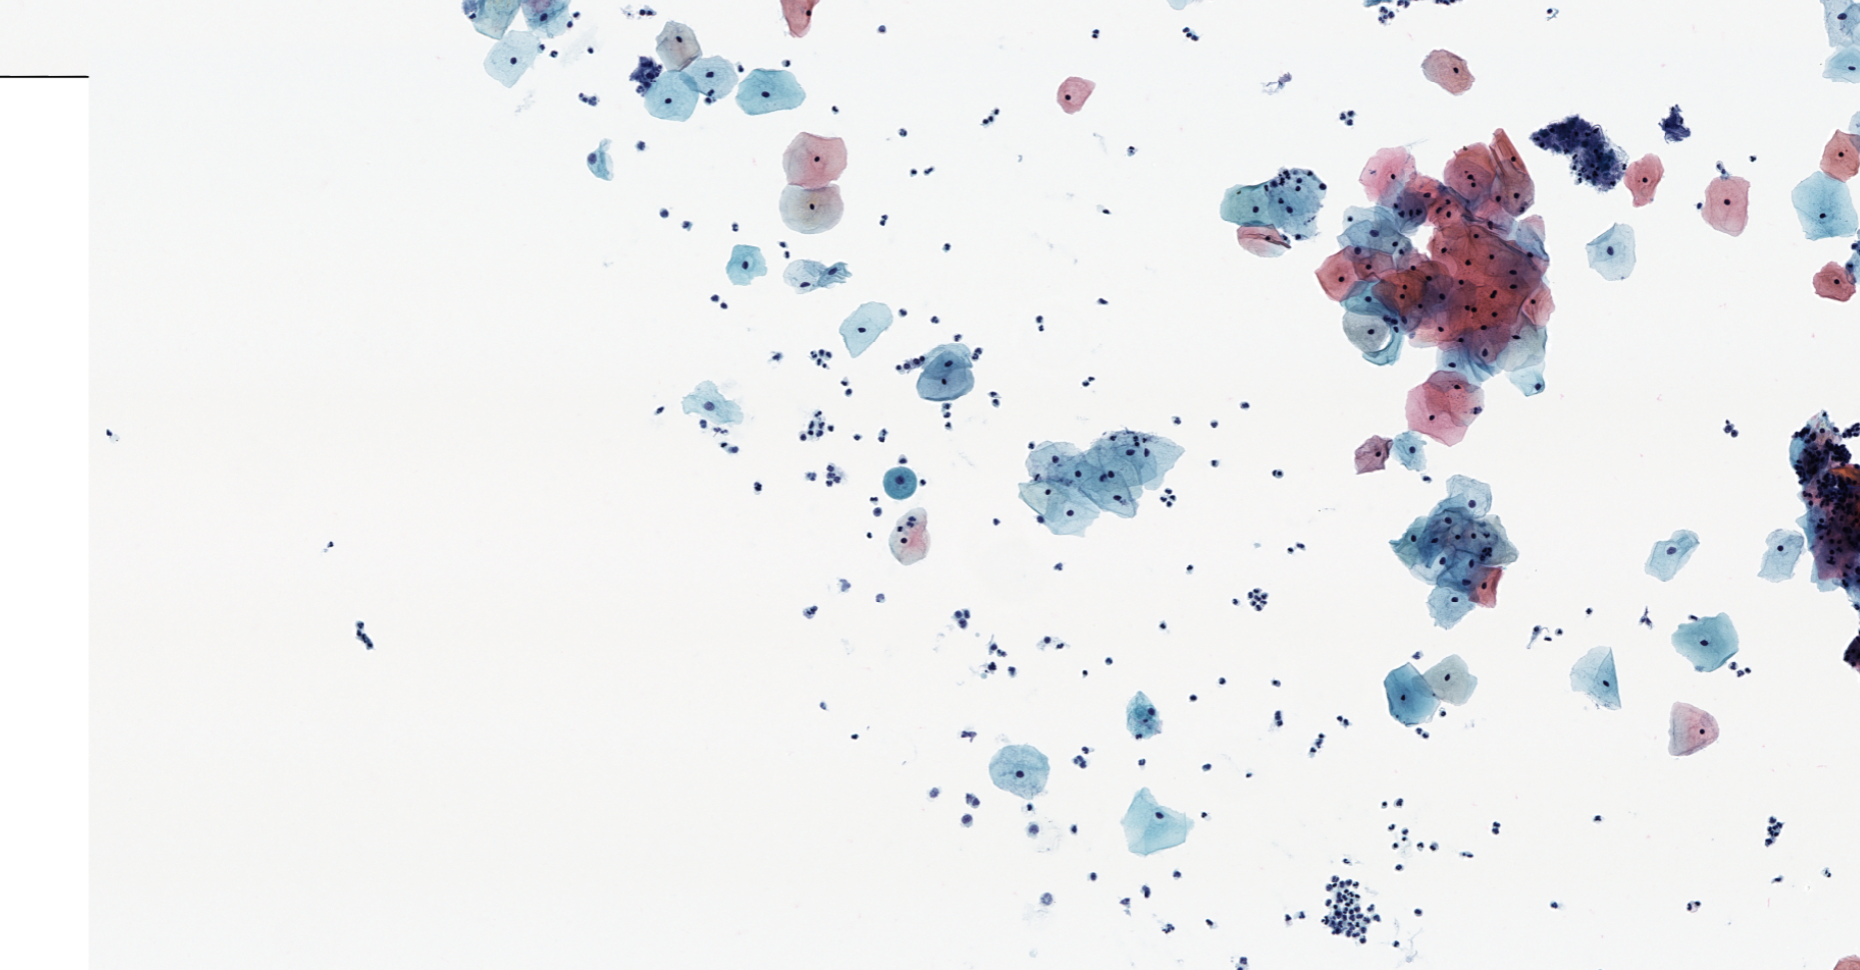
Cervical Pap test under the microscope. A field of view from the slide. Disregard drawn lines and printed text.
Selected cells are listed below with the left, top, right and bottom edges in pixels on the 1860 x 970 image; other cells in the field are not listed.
1. Squamous metaplasia: left=848, top=429, right=966, bottom=530